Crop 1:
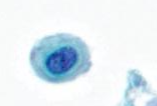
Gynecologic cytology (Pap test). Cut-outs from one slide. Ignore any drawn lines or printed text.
{"finding": "parabasal cell(s)", "category": "normal cellular component"}
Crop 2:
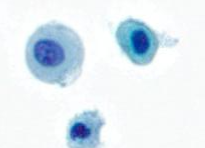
{"finding": "parabasal cell(s)", "category": "normal cellular component"}